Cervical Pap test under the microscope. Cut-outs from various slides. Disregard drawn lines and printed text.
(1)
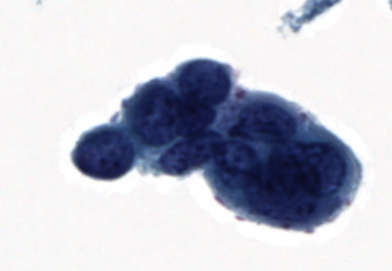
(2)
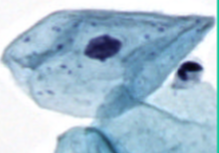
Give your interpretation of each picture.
Image 1: high-grade squamous intraepithelial lesion (HSIL)
Image 2: intermediate squamous cell(s)